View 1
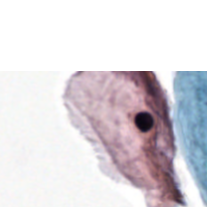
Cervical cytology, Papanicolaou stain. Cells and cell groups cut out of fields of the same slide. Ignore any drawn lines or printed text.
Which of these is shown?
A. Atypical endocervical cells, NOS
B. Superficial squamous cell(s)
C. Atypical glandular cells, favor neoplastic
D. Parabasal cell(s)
B. Superficial squamous cell(s)
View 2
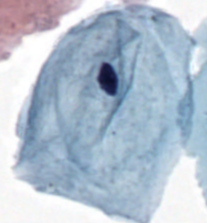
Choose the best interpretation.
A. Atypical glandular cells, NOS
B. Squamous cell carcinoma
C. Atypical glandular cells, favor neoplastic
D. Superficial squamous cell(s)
D. Superficial squamous cell(s)